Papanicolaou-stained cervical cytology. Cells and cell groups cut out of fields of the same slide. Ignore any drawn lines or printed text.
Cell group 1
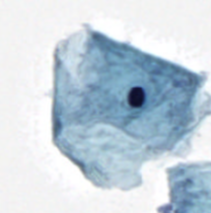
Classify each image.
Superficial squamous cell(s).
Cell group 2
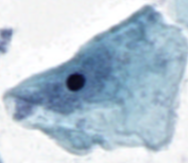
This shows superficial squamous cell(s).
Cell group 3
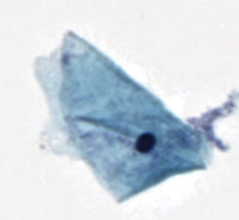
Superficial squamous cell(s).
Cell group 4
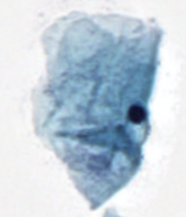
Superficial squamous cell(s).
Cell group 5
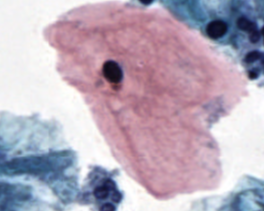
Seen here: superficial squamous cell(s) (category: normal cellular component).